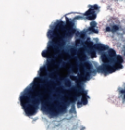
Papanicolaou-stained cervical cytology.
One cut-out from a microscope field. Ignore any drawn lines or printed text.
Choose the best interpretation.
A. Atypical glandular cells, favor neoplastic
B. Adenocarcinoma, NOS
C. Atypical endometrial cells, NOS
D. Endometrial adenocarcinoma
A. Atypical glandular cells, favor neoplastic